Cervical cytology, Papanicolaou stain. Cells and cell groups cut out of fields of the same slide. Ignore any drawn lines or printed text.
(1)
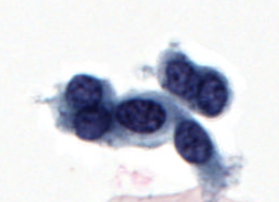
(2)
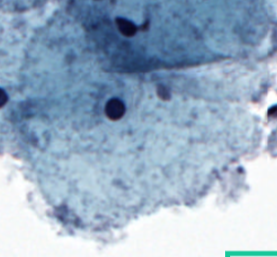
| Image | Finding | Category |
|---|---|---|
| 1 | high-grade squamous intraepithelial lesion (HSIL) | epithelial cell abnormality, squamous |
| 2 | intermediate squamous cell(s) | normal cellular component |